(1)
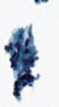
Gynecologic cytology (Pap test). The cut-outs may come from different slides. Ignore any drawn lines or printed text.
The finding here is polymorphonuclear neutrophil(s).
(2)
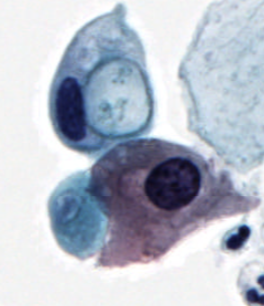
ASC-H. Category: epithelial cell abnormality, squamous.
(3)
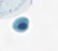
Seen here: squamous metaplasia (category: non-neoplastic finding).